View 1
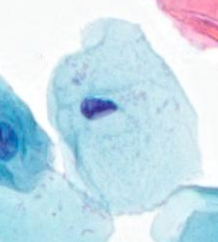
Cervical cytology, Papanicolaou stain.
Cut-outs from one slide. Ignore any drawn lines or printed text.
Read as intermediate squamous cell(s).
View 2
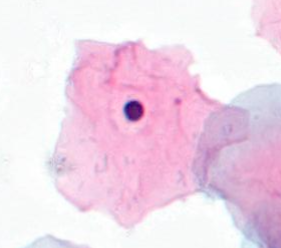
This shows superficial squamous cell(s).
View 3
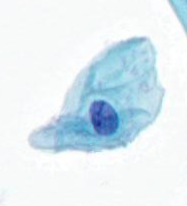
Intermediate squamous cell(s). Category: normal cellular component.
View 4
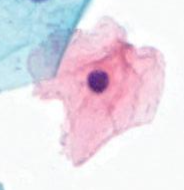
The finding here is superficial squamous cell(s).